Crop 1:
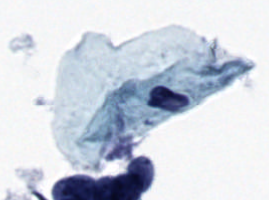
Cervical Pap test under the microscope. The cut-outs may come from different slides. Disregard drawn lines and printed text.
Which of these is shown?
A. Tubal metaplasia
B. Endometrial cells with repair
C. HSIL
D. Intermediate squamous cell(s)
D. Intermediate squamous cell(s)
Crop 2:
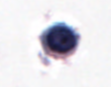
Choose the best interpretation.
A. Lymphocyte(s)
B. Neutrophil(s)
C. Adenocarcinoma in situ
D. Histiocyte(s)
A. Lymphocyte(s)